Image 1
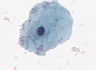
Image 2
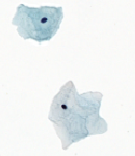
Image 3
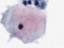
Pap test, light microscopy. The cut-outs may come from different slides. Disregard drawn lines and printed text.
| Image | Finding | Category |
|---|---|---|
| 1 | intermediate squamous cell(s) | normal cellular component |
| 2 | superficial squamous cell(s) | normal cellular component |
| 3 | superficial squamous cell(s) | normal cellular component |